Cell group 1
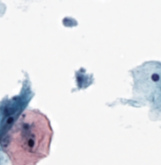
Papanicolaou-stained cervical cytology.
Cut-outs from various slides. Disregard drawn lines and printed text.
Finding: Trichomonas vaginalis
Category: organism
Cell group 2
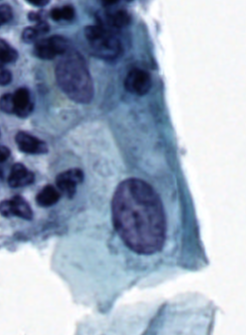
Finding: LSIL
Category: epithelial cell abnormality, squamous
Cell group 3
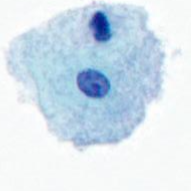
Finding: Gardnerella vaginalis
Category: organism
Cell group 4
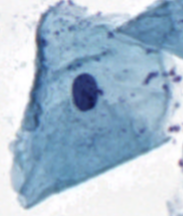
Finding: intermediate squamous cell(s)
Category: normal cellular component
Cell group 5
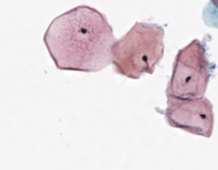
Finding: superficial squamous cell(s)
Category: normal cellular component
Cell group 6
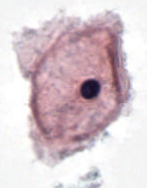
Finding: superficial squamous cell(s)
Category: normal cellular component
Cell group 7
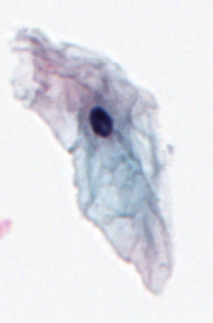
Finding: superficial squamous cell(s)
Category: normal cellular component
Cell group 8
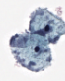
Finding: Gardnerella vaginalis
Category: organism